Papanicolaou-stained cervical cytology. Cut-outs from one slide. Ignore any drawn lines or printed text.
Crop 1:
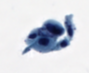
Parabasal cell(s). Category: normal cellular component.
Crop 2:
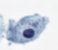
Atypical squamous cells of undetermined significance (ASC-US). Category: epithelial cell abnormality, squamous.
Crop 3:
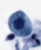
Atypical squamous cells of undetermined significance (ASC-US).
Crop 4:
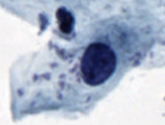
This shows atypical squamous cells of undetermined significance (ASC-US).
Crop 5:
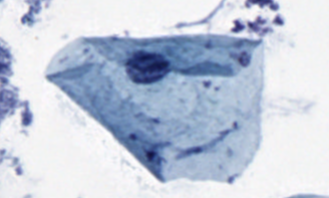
Intermediate squamous cell(s). Category: normal cellular component.